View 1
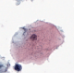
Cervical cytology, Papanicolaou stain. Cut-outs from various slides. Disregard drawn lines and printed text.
{"finding": "superficial squamous cell(s)", "category": "normal cellular component"}
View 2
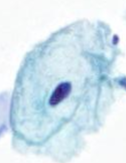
{"finding": "superficial squamous cell(s)", "category": "normal cellular component"}
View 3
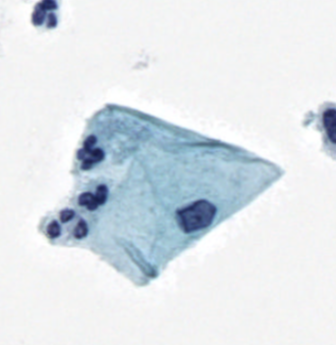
{"finding": "intermediate squamous cell(s)", "category": "normal cellular component"}
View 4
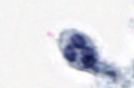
{"finding": "neutrophil(s)"}
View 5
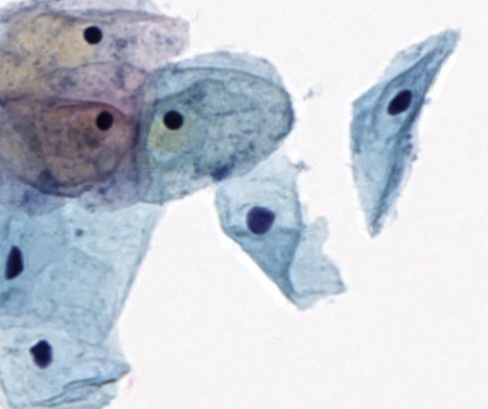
{"finding": "superficial squamous cell(s)", "category": "normal cellular component"}
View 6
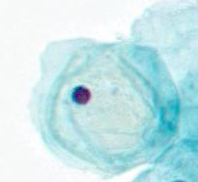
{"finding": "superficial squamous cell(s)", "category": "normal cellular component"}